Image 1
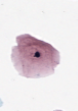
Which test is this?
Gynecologic cytology (Pap test).
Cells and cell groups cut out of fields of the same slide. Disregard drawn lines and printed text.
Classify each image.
This shows superficial squamous cell(s).
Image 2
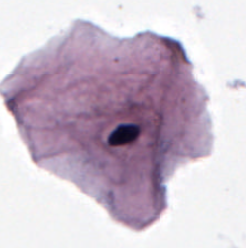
Read as superficial squamous cell(s).